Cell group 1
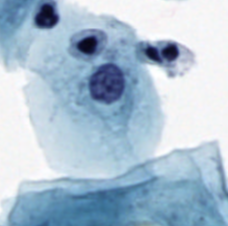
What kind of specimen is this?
Cervical Pap test under the microscope.
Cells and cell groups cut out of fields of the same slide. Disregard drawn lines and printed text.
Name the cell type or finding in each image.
Intermediate squamous cell(s).
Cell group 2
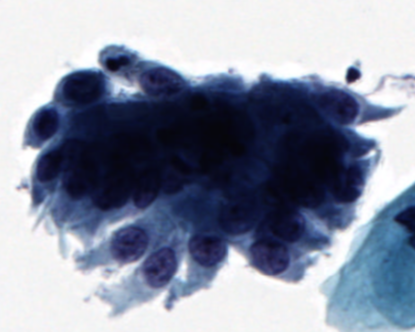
Endocervical glandular cell(s).
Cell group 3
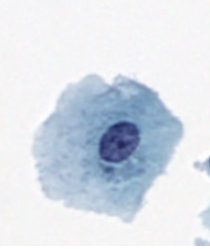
Intermediate squamous cell(s).
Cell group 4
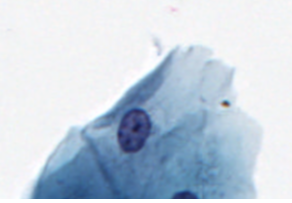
This shows intermediate squamous cell(s).
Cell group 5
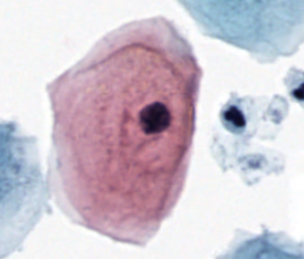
Superficial squamous cell(s).
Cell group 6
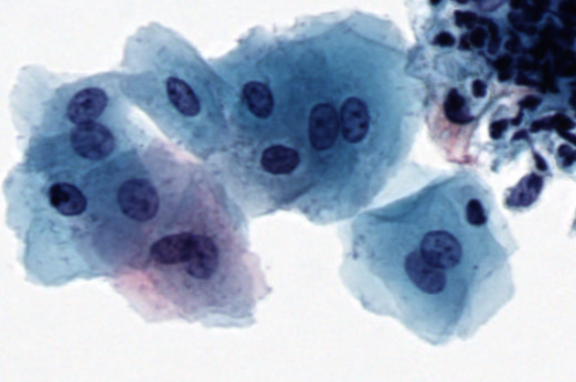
Intermediate squamous cell(s).
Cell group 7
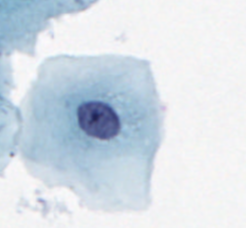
Read as intermediate squamous cell(s).
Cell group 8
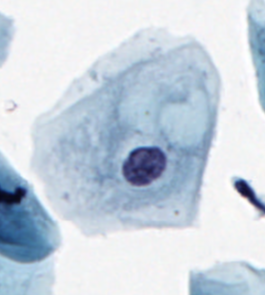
Intermediate squamous cell(s). Category: normal cellular component.